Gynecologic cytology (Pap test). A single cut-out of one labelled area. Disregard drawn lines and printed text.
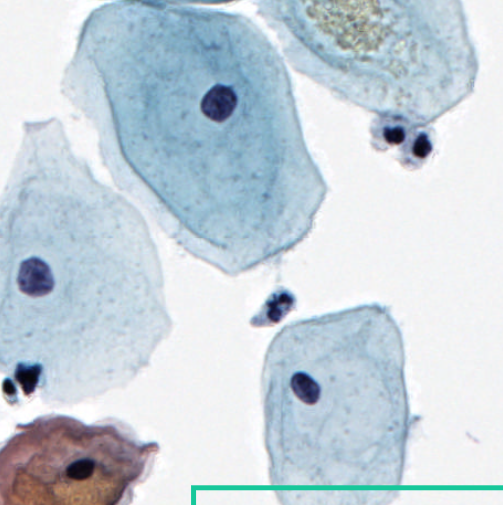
This shows intermediate squamous cell(s).